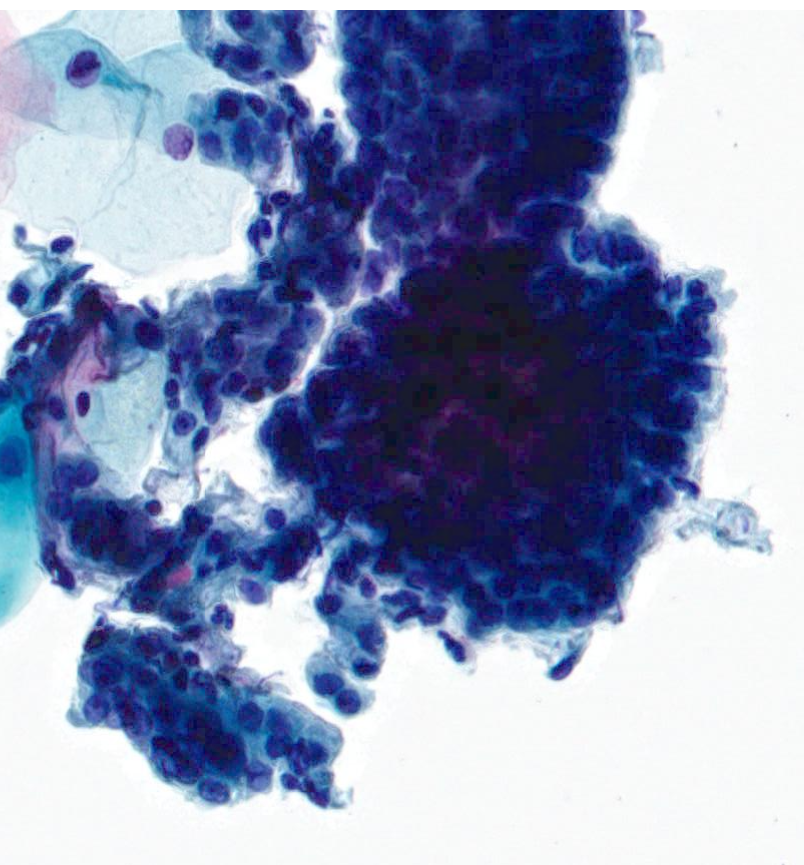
Gynecologic cytology (Pap test).
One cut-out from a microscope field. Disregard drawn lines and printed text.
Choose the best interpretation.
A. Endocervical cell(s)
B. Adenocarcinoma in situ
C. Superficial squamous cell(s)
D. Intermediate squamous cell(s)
A. Endocervical cell(s)